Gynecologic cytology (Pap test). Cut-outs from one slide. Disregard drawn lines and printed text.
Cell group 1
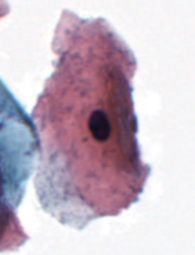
Finding: superficial squamous cell(s)
Category: normal cellular component
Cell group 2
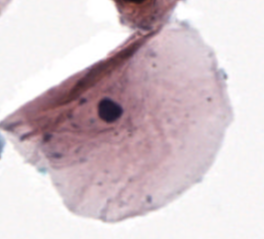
Finding: superficial squamous cell(s)
Category: normal cellular component
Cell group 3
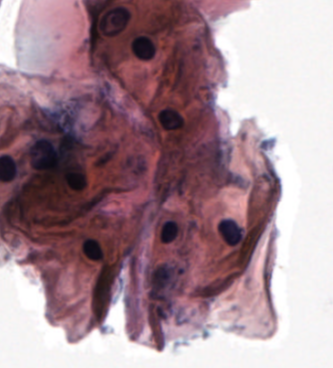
Finding: superficial squamous cell(s)
Category: normal cellular component
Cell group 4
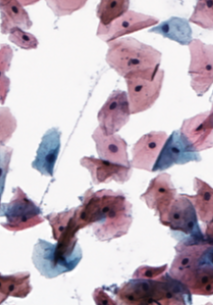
Finding: Candida spp.
Category: organism